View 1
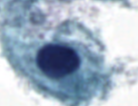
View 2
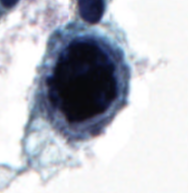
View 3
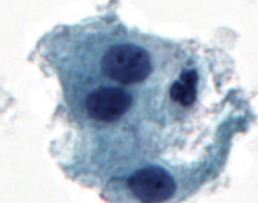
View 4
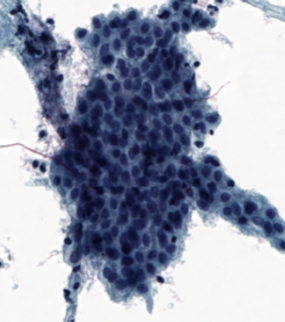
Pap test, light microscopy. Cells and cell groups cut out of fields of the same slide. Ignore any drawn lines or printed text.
View 1: intermediate squamous cell(s)
View 2: high-grade squamous intraepithelial lesion (HSIL)
View 3: intermediate squamous cell(s)
View 4: parabasal cell(s)